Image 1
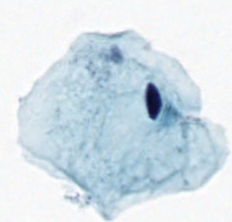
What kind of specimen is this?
Pap test, light microscopy.
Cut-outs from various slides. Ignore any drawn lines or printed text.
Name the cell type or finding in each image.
Intermediate squamous cell(s).
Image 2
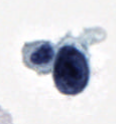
This shows HSIL.
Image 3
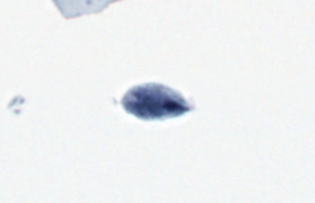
Trichomonas vaginalis.
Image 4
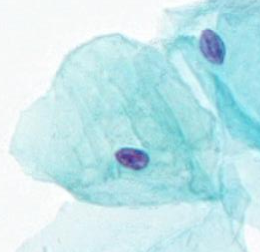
This shows intermediate squamous cell(s).
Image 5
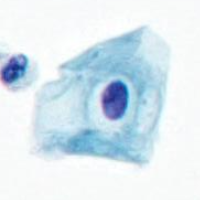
Intermediate squamous cell(s). Category: normal cellular component.
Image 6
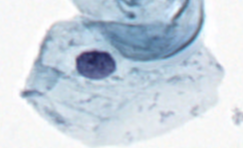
Seen here: intermediate squamous cell(s) (category: normal cellular component).
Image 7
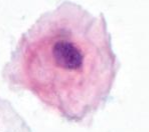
Keratotic change.
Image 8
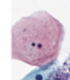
Superficial squamous cell(s). Category: normal cellular component.